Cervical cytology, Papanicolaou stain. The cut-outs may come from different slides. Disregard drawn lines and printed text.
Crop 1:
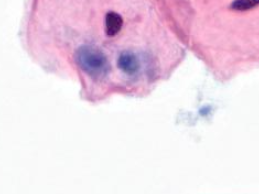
Trichomonas vaginalis. Category: organism.
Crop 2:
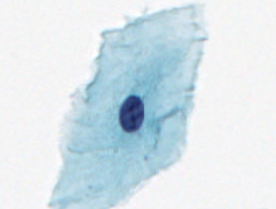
Read as intermediate squamous cell(s).
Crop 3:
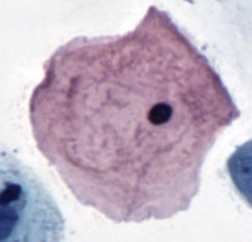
Read as superficial squamous cell(s).
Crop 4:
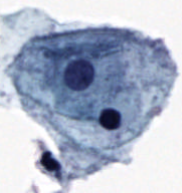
Interpretation: shift in flora suggestive of bacterial vaginosis.
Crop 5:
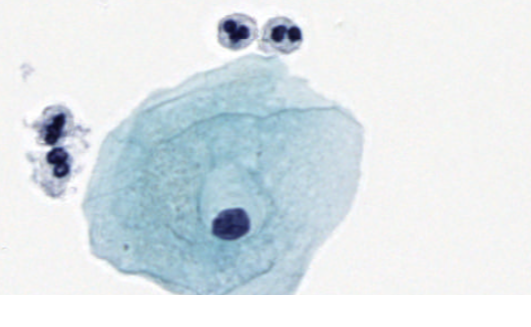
The finding here is intermediate squamous cell(s).